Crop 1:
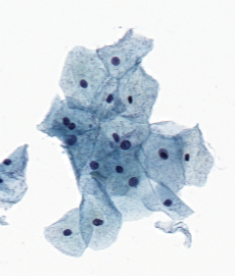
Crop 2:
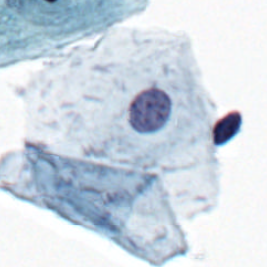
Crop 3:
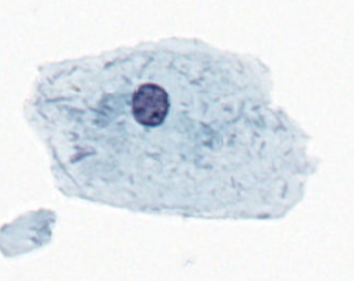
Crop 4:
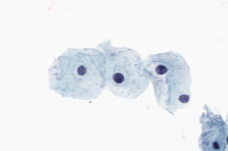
Cervical Pap test under the microscope.
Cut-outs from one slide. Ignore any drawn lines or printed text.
Crop 1: intermediate squamous cell(s)
Crop 2: intermediate squamous cell(s)
Crop 3: intermediate squamous cell(s)
Crop 4: intermediate squamous cell(s)